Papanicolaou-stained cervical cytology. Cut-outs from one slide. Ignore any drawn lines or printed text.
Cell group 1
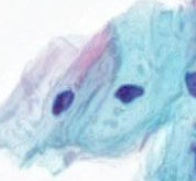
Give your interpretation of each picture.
Superficial squamous cell(s).
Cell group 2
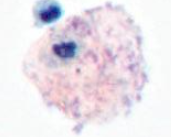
The finding here is superficial squamous cell(s).
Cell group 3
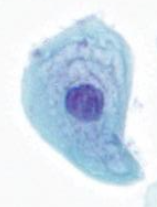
Squamous metaplasia.
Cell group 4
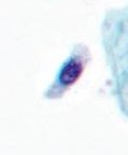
Endocervical cell(s).
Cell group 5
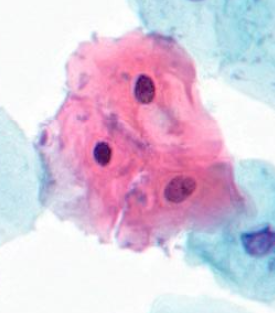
Superficial squamous cell(s). Category: normal cellular component.
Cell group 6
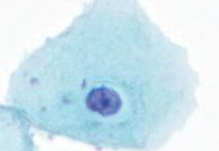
Read as superficial squamous cell(s).